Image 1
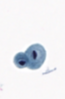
Pap test, light microscopy.
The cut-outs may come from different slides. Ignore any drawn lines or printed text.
Squamous metaplasia.
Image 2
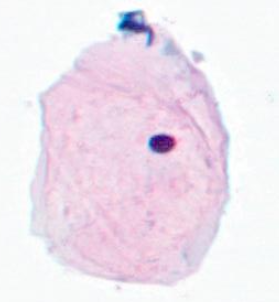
The finding here is superficial squamous cell(s).